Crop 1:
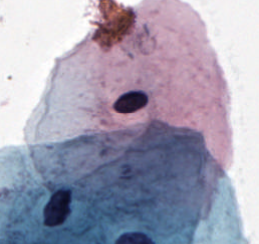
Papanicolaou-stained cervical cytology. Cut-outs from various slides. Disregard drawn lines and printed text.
Superficial squamous cell(s). Category: normal cellular component.
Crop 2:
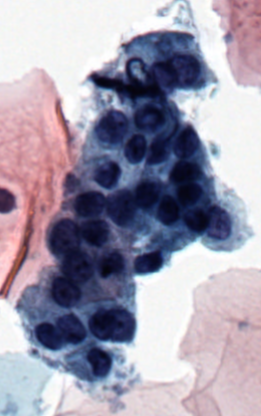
Seen here: endocervical glandular cell(s) (category: normal cellular component).
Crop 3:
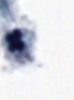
This shows neutrophil(s).